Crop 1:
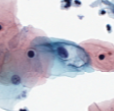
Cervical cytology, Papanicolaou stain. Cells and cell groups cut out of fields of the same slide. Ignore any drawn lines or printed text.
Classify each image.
Atypical squamous cells of undetermined significance (ASC-US).
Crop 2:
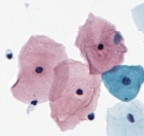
This shows superficial squamous cell(s).
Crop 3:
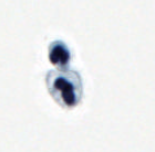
Interpretation: polymorphonuclear neutrophil(s).
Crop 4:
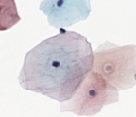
Interpretation: superficial squamous cell(s).
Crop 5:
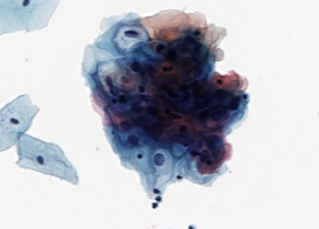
This shows low-grade squamous intraepithelial lesion (LSIL).
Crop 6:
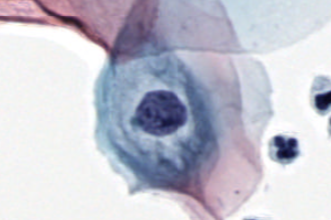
Seen here: atypical squamous cells of undetermined significance (ASC-US) (category: epithelial cell abnormality, squamous).